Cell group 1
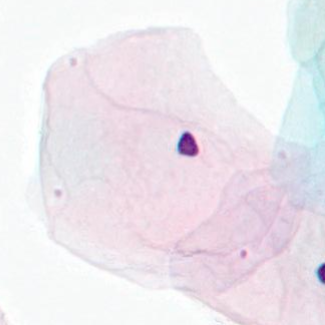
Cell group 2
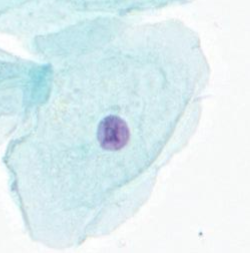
Papanicolaou-stained cervical cytology.
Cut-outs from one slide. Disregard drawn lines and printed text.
Cell group 1: superficial squamous cell(s)
Cell group 2: intermediate squamous cell(s)